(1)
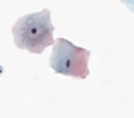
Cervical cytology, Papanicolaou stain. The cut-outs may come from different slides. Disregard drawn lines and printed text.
The finding here is superficial squamous cell(s).
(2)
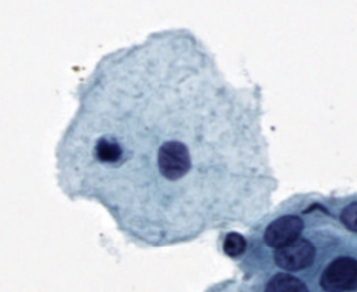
Read as intermediate squamous cell(s).
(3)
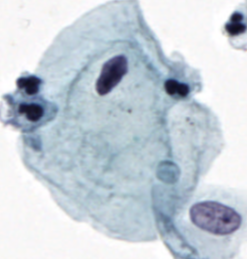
Read as superficial squamous cell(s).
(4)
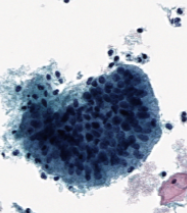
This shows endocervical glandular cell(s).
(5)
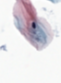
Superficial squamous cell(s). Category: normal cellular component.
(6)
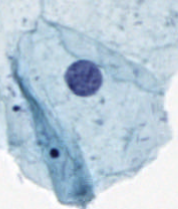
Seen here: intermediate squamous cell(s) (category: normal cellular component).